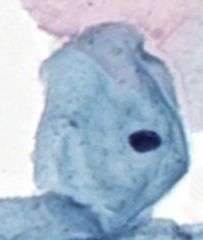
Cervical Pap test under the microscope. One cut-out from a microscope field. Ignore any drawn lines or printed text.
Interpretation: intermediate squamous cell(s).